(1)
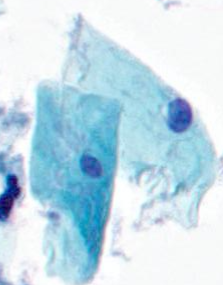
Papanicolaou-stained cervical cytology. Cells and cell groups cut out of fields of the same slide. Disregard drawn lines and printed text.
Intermediate squamous cell(s). Category: normal cellular component.
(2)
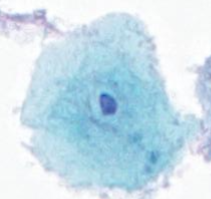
The finding here is intermediate squamous cell(s).